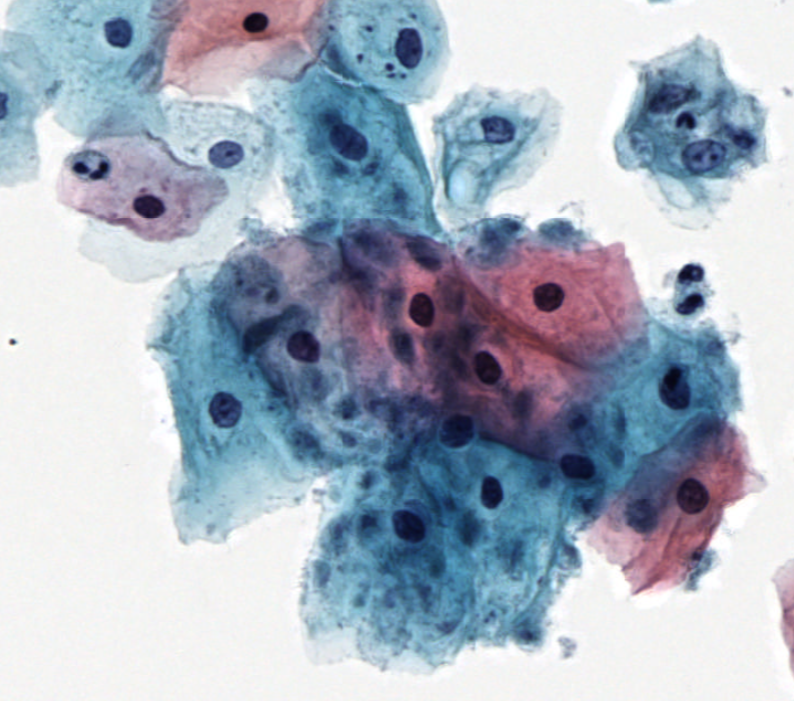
Cervical Pap test under the microscope.
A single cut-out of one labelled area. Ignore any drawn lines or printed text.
{"finding": "intermediate squamous cell(s)", "category": "normal cellular component"}